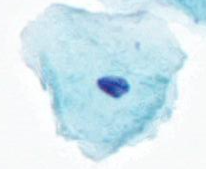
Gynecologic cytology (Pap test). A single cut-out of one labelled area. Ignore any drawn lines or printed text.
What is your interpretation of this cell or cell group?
Interpretation: intermediate squamous cell(s).